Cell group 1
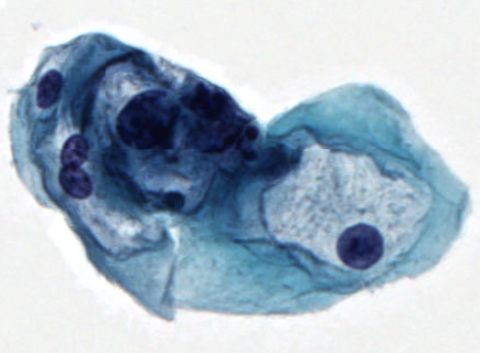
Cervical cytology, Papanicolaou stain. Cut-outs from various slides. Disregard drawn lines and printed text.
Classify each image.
This shows low-grade squamous intraepithelial lesion (LSIL).
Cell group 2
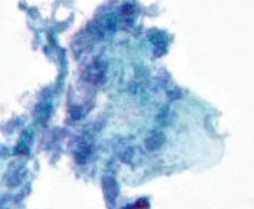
Seen here: shift in flora suggestive of bacterial vaginosis (category: organism).
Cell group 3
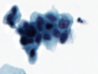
The finding here is squamous metaplasia.
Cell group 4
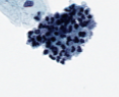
This shows neutrophil(s).
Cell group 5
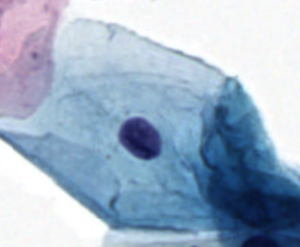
Read as intermediate squamous cell(s).